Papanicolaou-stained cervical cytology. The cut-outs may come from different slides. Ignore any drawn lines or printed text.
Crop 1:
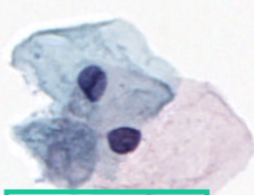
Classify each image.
Interpretation: intermediate squamous cell(s).
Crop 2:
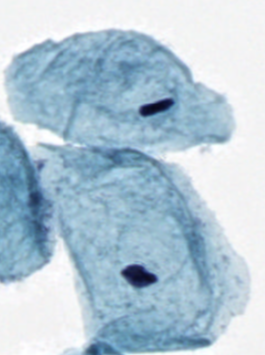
Superficial squamous cell(s).
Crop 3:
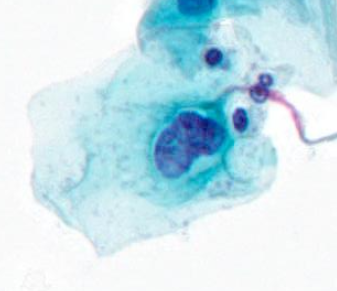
Read as LSIL.
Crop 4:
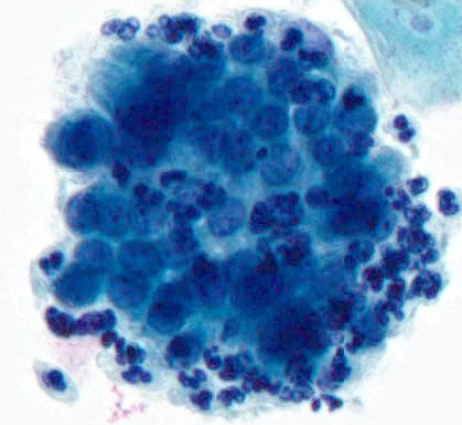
The finding here is endocervical cells with repair.
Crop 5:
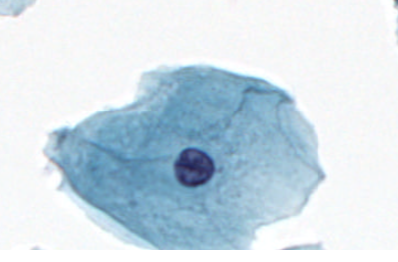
Intermediate squamous cell(s). Category: normal cellular component.